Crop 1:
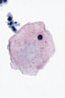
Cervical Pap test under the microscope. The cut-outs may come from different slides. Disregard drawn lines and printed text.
Superficial squamous cell(s).
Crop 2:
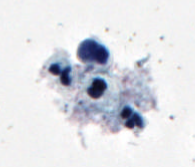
Interpretation: neutrophil(s).
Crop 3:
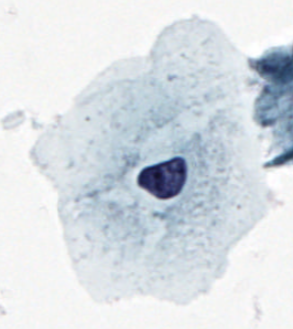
Intermediate squamous cell(s). Category: normal cellular component.
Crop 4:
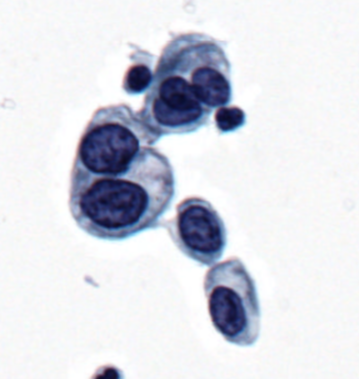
Interpretation: endocervical adenocarcinoma.
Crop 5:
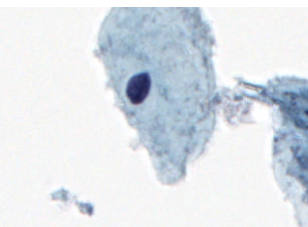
The finding here is superficial squamous cell(s).